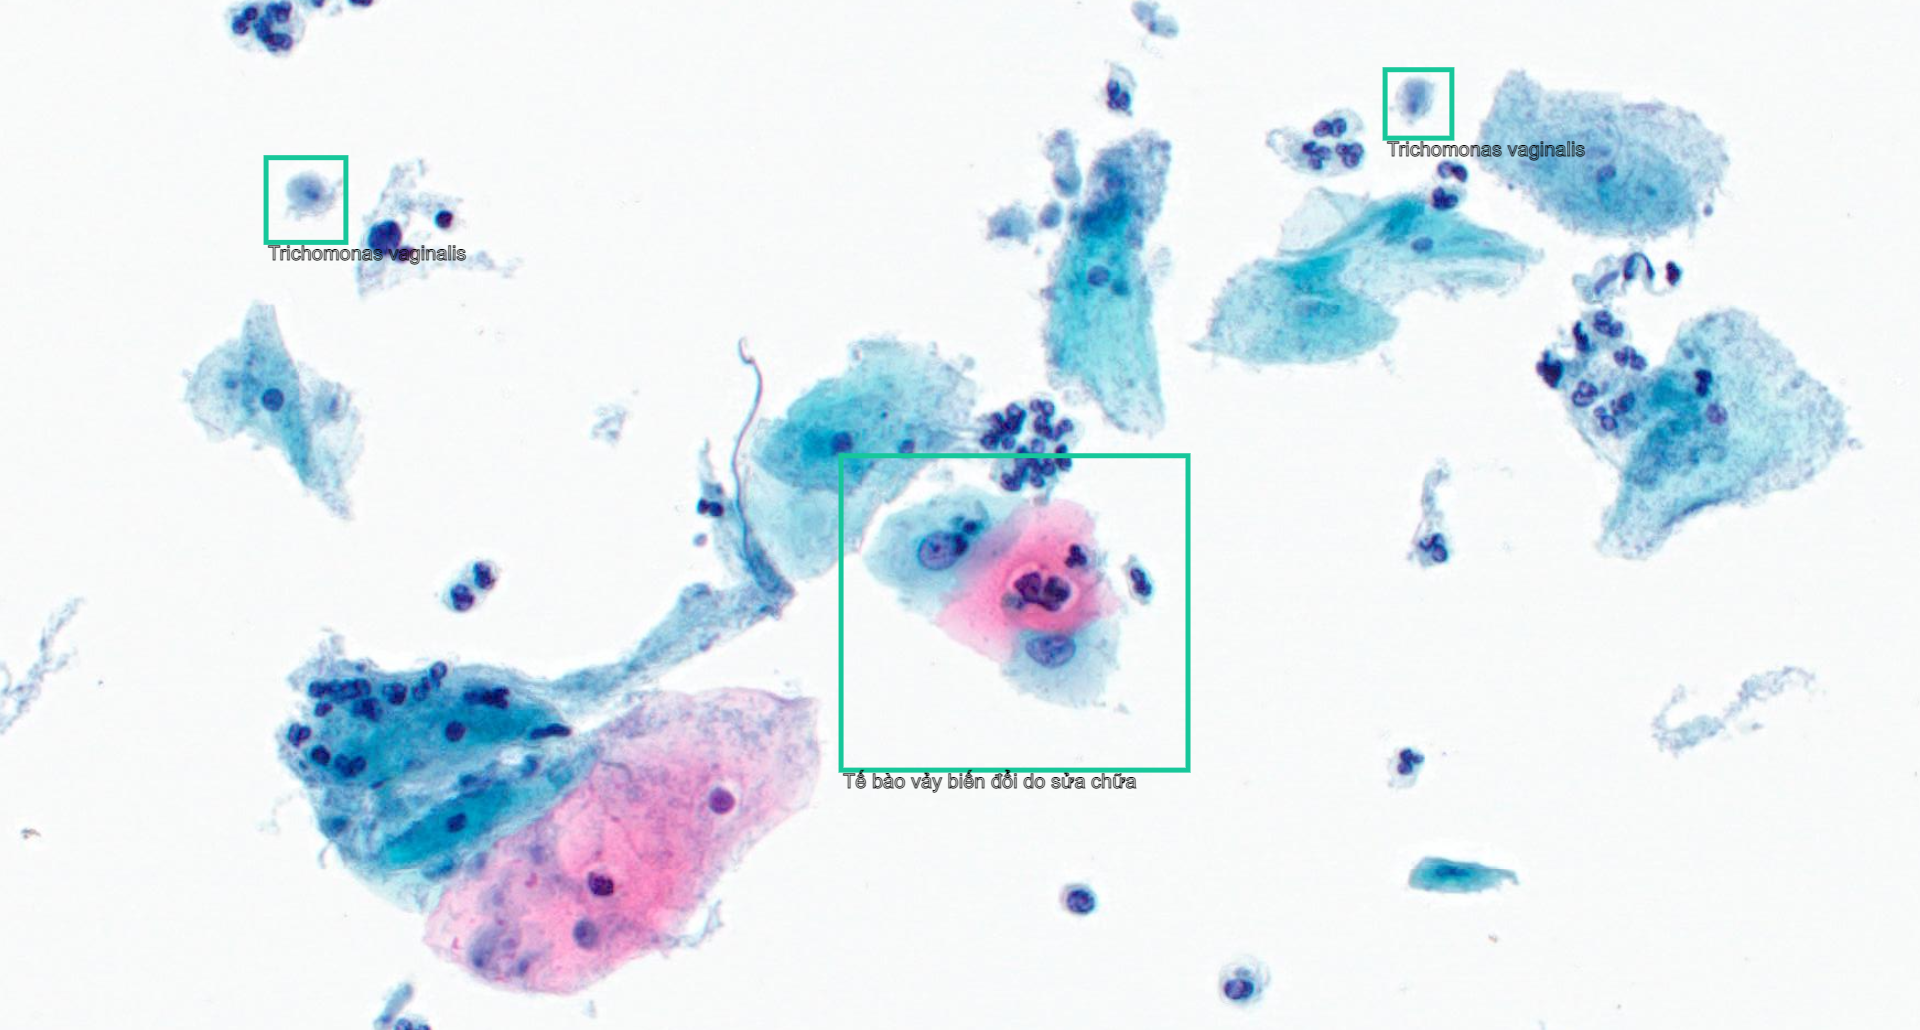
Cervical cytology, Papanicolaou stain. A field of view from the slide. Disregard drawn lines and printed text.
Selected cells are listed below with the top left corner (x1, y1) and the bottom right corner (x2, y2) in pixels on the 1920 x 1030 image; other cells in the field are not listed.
- x1=841, y1=456, x2=1188, y2=770: squamous cell(s) with repair